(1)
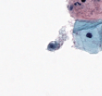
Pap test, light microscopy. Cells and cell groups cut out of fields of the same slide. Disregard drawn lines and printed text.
This shows Trichomonas vaginalis.
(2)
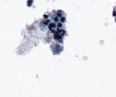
Interpretation: Trichomonas vaginalis.
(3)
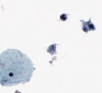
Seen here: Trichomonas vaginalis (category: organism).
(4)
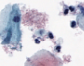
This shows Trichomonas vaginalis.